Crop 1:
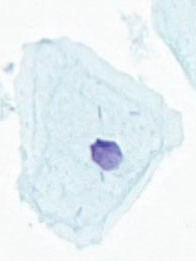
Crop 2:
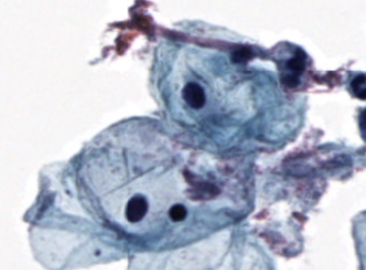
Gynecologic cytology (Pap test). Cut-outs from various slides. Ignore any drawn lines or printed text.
Crop 1: intermediate squamous cell(s)
Crop 2: intermediate squamous cell(s)